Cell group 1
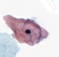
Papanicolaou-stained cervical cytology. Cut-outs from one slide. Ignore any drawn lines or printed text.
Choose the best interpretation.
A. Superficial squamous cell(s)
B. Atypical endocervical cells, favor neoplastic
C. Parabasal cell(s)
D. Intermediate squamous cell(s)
A. Superficial squamous cell(s)
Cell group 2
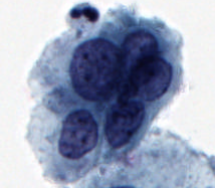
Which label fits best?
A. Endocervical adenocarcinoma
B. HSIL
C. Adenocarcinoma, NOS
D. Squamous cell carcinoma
B. HSIL